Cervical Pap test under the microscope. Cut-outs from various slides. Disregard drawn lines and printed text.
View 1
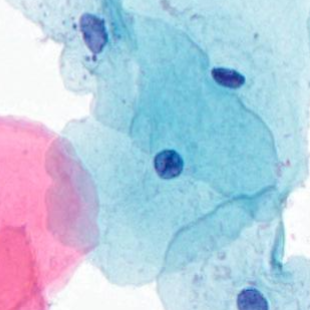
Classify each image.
This shows intermediate squamous cell(s).
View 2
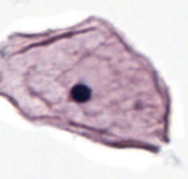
Superficial squamous cell(s).
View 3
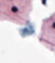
Read as Trichomonas vaginalis.